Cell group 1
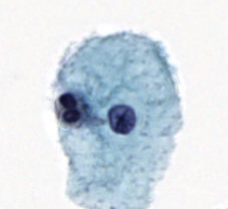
Papanicolaou-stained cervical cytology.
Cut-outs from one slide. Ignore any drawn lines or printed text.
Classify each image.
This shows intermediate squamous cell(s).
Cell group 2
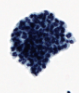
The finding here is polymorphonuclear neutrophil(s).
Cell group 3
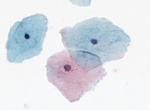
Superficial squamous cell(s). Category: normal cellular component.
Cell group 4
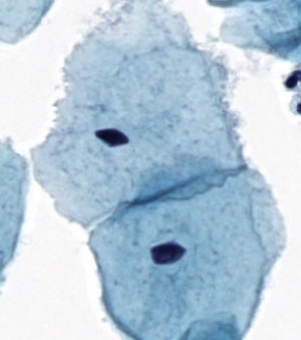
The finding here is superficial squamous cell(s).